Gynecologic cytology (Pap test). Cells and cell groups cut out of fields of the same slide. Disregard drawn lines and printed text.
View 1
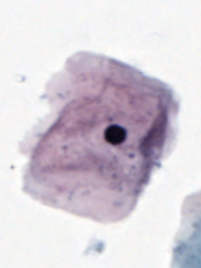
Interpretation: superficial squamous cell(s).
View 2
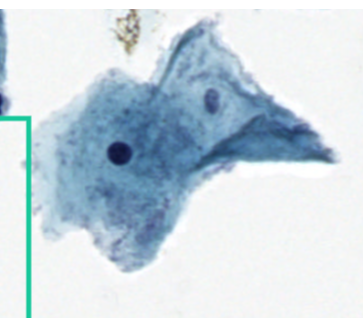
This shows superficial squamous cell(s).
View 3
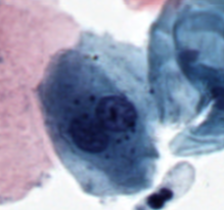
This shows ASC-US.
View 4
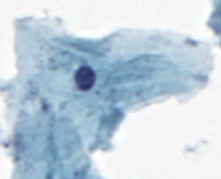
Intermediate squamous cell(s).
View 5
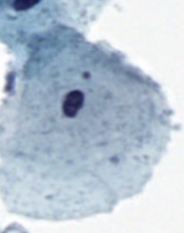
Read as superficial squamous cell(s).